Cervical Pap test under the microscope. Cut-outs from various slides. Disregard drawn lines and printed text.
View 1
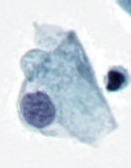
Read as intermediate squamous cell(s).
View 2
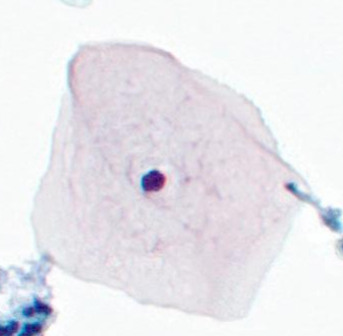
The finding here is superficial squamous cell(s).
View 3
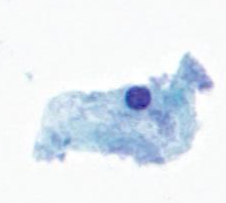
The finding here is Gardnerella vaginalis.
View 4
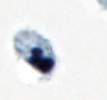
Interpretation: neutrophil(s).
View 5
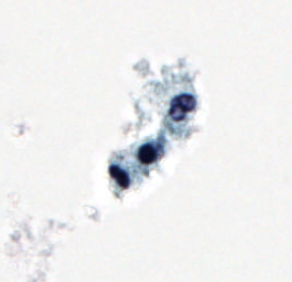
This shows neutrophil(s).
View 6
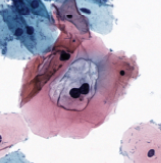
LSIL.
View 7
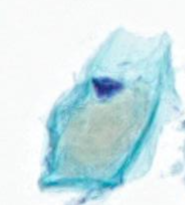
The finding here is superficial squamous cell(s).
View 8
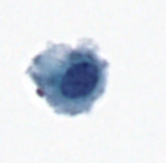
This shows squamous metaplasia.